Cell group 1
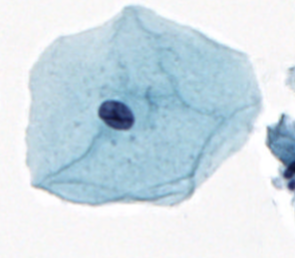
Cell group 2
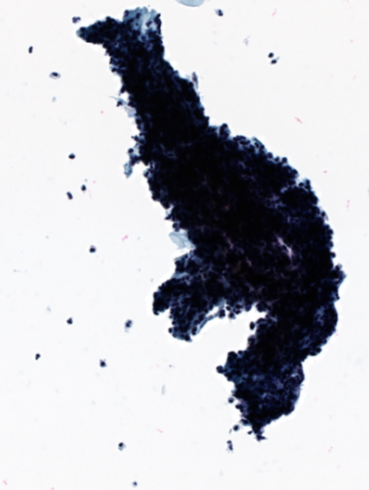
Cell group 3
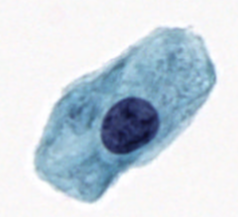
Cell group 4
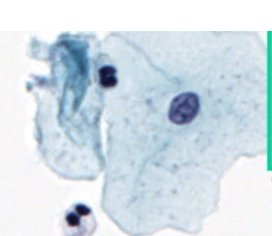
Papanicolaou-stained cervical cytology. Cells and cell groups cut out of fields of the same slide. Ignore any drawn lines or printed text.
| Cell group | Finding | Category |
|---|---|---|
| 1 | intermediate squamous cell(s) | normal cellular component |
| 2 | polymorphonuclear neutrophil(s) | - |
| 3 | low-grade squamous intraepithelial lesion (LSIL) | epithelial cell abnormality, squamous |
| 4 | intermediate squamous cell(s) | normal cellular component |